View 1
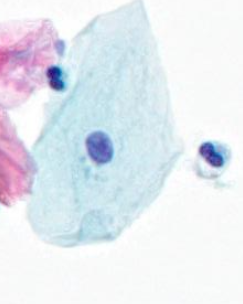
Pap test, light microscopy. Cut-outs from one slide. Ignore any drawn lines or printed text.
Interpretation: intermediate squamous cell(s).
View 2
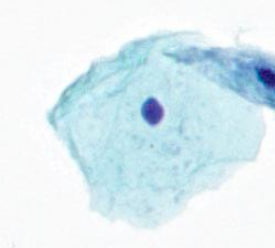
Read as intermediate squamous cell(s).
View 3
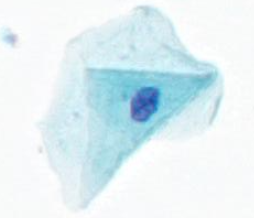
Interpretation: intermediate squamous cell(s).
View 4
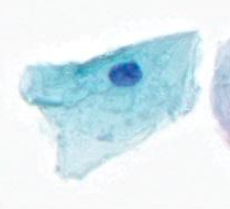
Intermediate squamous cell(s). Category: normal cellular component.
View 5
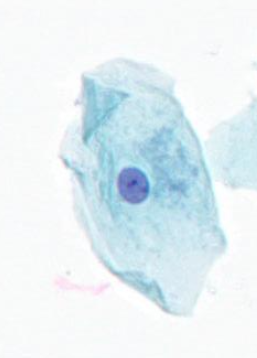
Intermediate squamous cell(s).